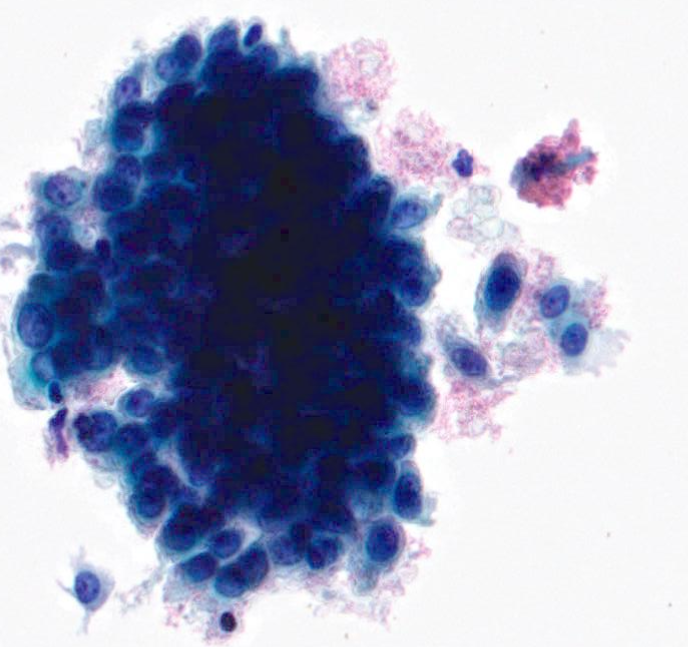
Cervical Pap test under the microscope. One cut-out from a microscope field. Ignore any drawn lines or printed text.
Read as high-grade squamous intraepithelial lesion (HSIL).